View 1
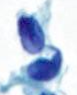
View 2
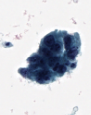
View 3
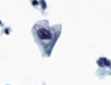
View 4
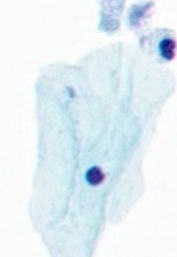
Gynecologic cytology (Pap test).
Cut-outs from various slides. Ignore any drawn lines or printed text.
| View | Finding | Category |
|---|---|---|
| 1 | atypical glandular cells, not otherwise specified (AGC-NOS) | epithelial cell abnormality, glandular |
| 2 | HSIL | epithelial cell abnormality, squamous |
| 3 | low-grade squamous intraepithelial lesion (LSIL) | epithelial cell abnormality, squamous |
| 4 | intermediate squamous cell(s) | normal cellular component |